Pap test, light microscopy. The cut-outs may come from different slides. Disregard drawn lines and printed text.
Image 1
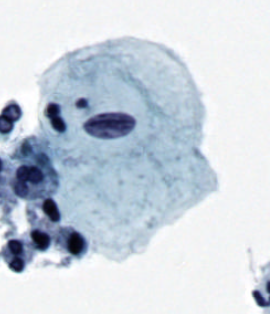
The finding here is intermediate squamous cell(s).
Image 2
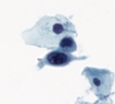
Read as ASC-H.
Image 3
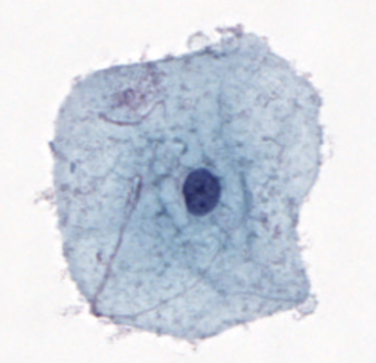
Read as intermediate squamous cell(s).
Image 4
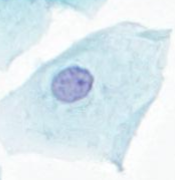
Intermediate squamous cell(s). Category: normal cellular component.
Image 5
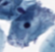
Gardnerella vaginalis (shift in flora suggestive of bacterial vaginosis).
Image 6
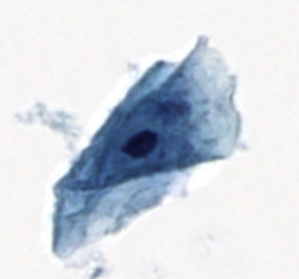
This shows superficial squamous cell(s).
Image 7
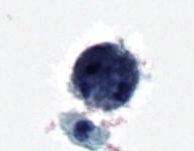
The finding here is HSIL.
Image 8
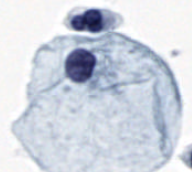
Seen here: intermediate squamous cell(s) (category: normal cellular component).